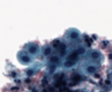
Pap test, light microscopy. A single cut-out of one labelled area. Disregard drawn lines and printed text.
Parabasal cell(s).